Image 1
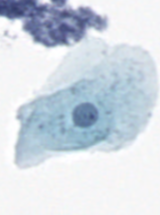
Cervical Pap test under the microscope.
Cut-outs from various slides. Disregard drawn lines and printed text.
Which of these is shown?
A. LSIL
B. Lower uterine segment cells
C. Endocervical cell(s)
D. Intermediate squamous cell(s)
D. Intermediate squamous cell(s)
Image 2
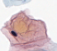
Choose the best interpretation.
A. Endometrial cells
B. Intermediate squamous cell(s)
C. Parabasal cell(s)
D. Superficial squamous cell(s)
D. Superficial squamous cell(s)